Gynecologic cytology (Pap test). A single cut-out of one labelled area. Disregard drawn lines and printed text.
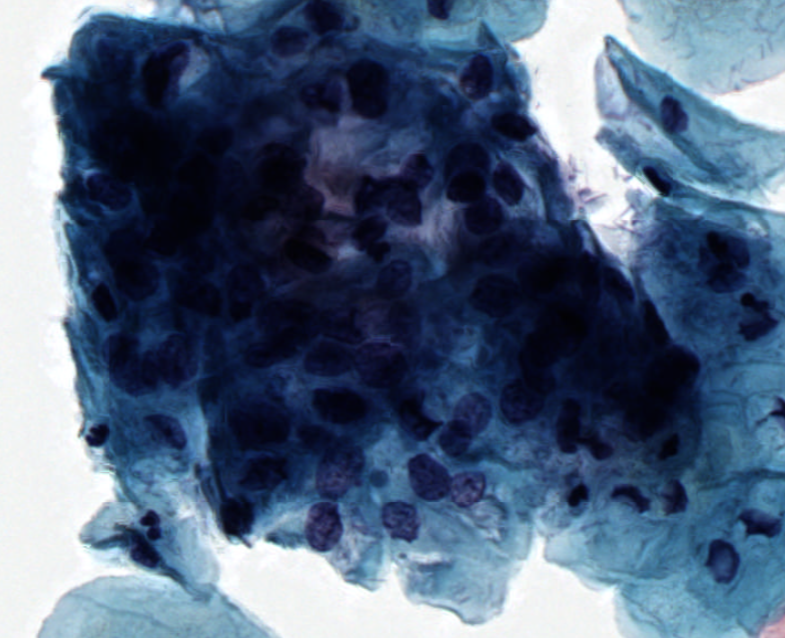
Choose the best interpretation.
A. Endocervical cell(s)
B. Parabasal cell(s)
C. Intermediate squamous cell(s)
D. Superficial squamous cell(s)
A. Endocervical cell(s)